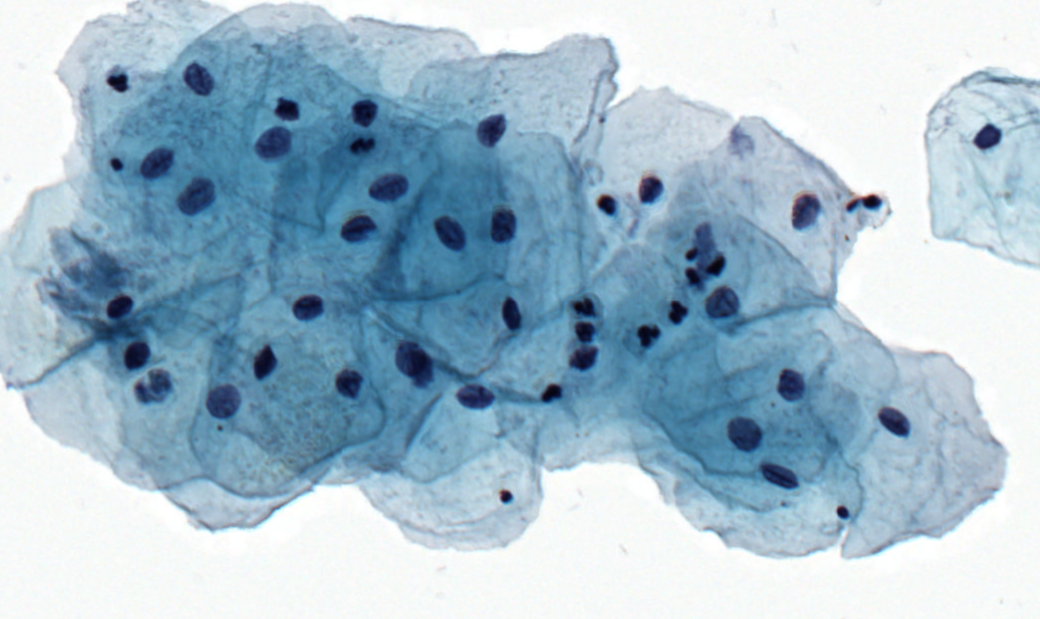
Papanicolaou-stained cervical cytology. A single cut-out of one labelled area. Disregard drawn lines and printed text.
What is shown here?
Seen here: intermediate squamous cell(s) (category: normal cellular component).